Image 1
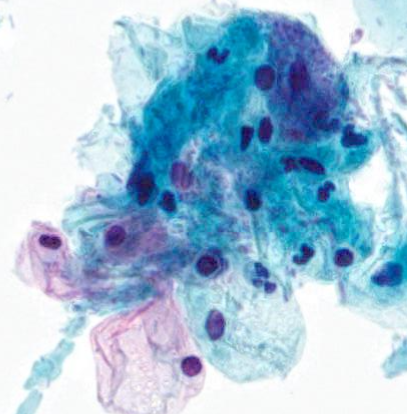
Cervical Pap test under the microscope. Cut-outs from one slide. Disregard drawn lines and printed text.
Read as fungal organisms morphologically consistent with Candida spp.
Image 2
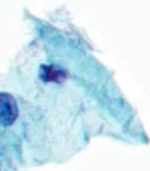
The finding here is superficial squamous cell(s).
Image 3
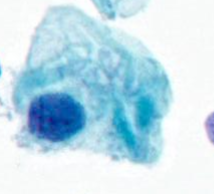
Read as LSIL.